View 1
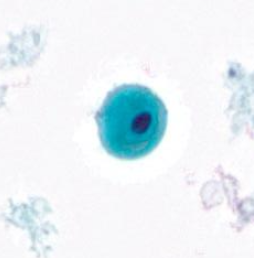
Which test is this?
Papanicolaou-stained cervical cytology.
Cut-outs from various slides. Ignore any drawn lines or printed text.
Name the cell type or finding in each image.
Interpretation: squamous metaplasia.
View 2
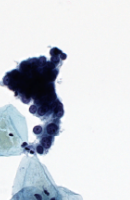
Atypical squamous cells, cannot exclude HSIL (ASC-H).
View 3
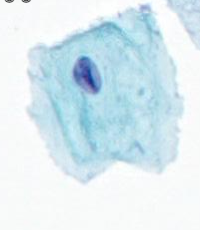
The finding here is intermediate squamous cell(s).
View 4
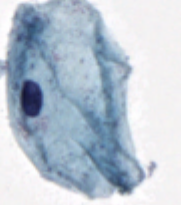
The finding here is intermediate squamous cell(s).
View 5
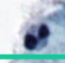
The finding here is polymorphonuclear neutrophil(s).